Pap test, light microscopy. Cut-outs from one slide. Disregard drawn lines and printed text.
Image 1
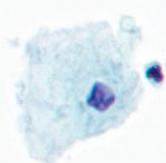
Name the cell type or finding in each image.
Read as intermediate squamous cell(s).
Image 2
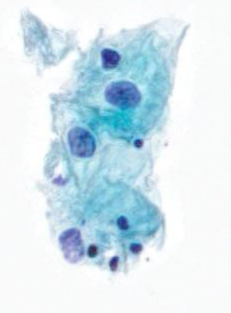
Seen here: intermediate squamous cell(s) (category: normal cellular component).
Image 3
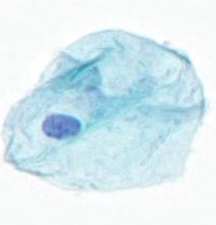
Interpretation: intermediate squamous cell(s).
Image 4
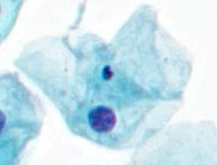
Intermediate squamous cell(s). Category: normal cellular component.
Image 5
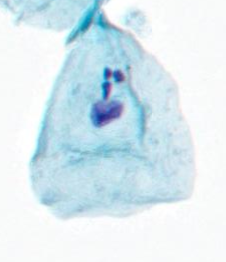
Intermediate squamous cell(s).